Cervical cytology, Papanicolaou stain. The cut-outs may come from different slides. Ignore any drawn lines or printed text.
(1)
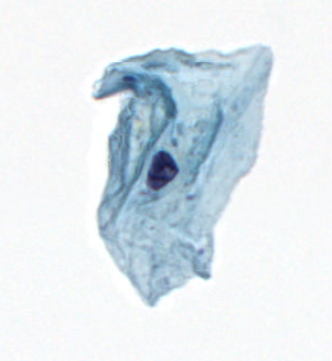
Finding: intermediate squamous cell(s)
Category: normal cellular component
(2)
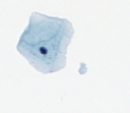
Finding: superficial squamous cell(s)
Category: normal cellular component
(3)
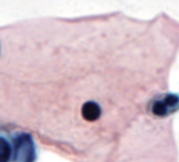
Finding: superficial squamous cell(s)
Category: normal cellular component
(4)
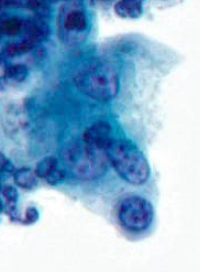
Finding: squamous metaplasia
Category: non-neoplastic finding
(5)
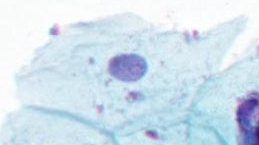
Finding: intermediate squamous cell(s)
Category: normal cellular component